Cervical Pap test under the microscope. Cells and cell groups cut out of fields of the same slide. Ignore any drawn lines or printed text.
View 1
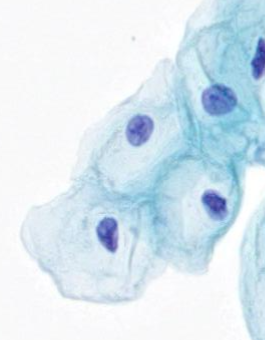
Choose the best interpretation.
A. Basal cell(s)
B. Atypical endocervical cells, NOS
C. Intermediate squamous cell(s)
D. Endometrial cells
C. Intermediate squamous cell(s)
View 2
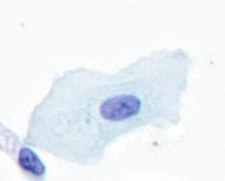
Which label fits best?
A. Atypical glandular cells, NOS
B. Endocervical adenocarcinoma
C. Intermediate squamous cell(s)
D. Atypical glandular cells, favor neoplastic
C. Intermediate squamous cell(s)
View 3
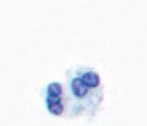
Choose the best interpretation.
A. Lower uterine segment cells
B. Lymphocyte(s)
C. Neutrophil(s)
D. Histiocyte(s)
C. Neutrophil(s)